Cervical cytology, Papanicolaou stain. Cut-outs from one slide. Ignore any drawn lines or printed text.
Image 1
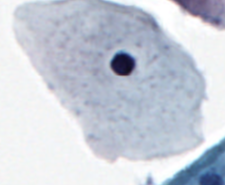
{"finding": "superficial squamous cell(s)", "category": "normal cellular component"}
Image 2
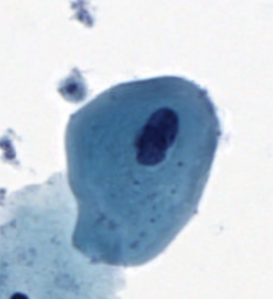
{"finding": "ASC-US", "category": "epithelial cell abnormality, squamous"}
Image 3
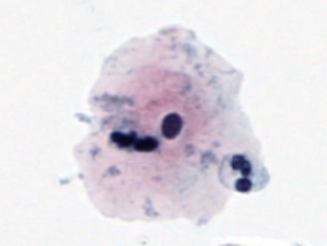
{"finding": "Gardnerella vaginalis", "category": "organism"}